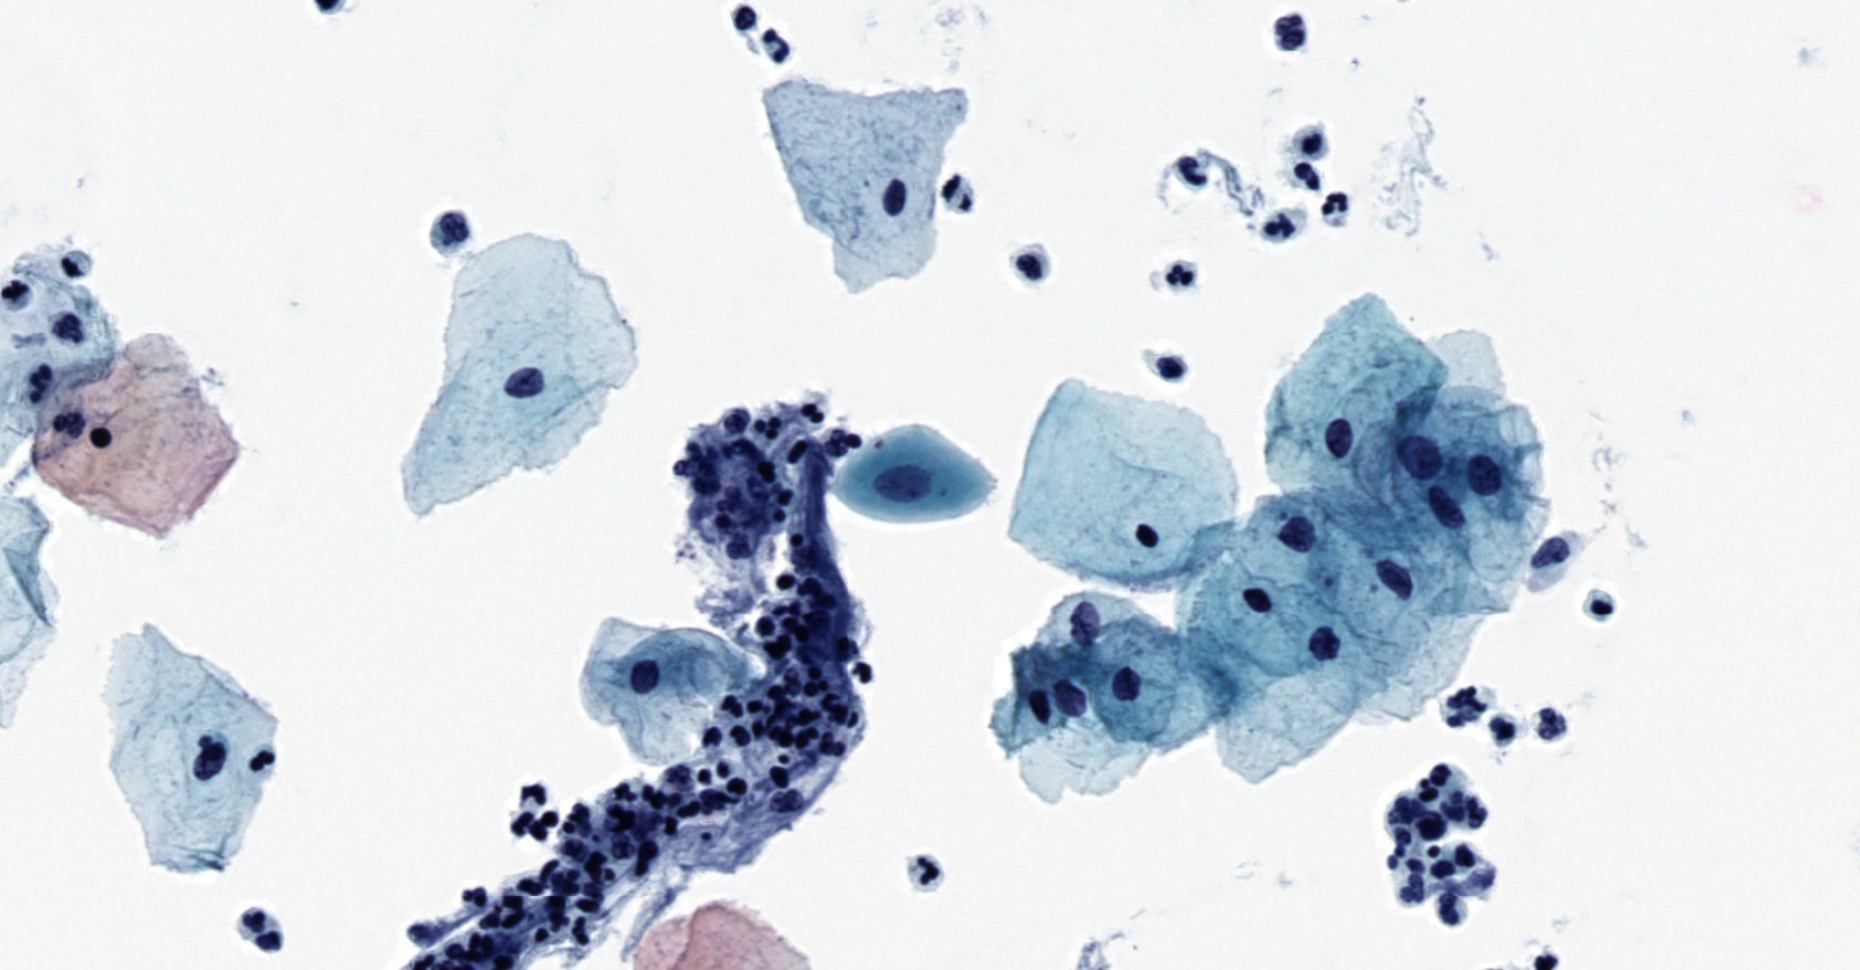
Cervical cytology, Papanicolaou stain.
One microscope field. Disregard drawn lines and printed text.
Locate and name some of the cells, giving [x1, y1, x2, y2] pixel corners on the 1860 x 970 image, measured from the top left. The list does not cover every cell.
Superficial squamous cell(s) at [0, 324, 249, 558]
Intermediate squamous cell(s) at [24, 622, 345, 890]
Intermediate squamous cell(s) at [387, 224, 682, 517]
Intermediate squamous cell(s) at [489, 576, 806, 781]
Superficial squamous cell(s) at [693, 36, 1066, 305]
Squamous metaplasia at [787, 379, 1029, 541]
Intermediate squamous cell(s) at [1351, 351, 1654, 637]